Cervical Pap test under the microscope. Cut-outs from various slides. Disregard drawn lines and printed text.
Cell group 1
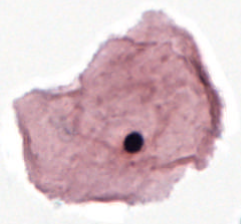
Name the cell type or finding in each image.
Superficial squamous cell(s).
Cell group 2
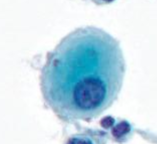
This shows squamous metaplasia.
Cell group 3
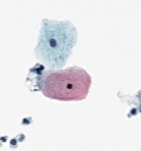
Interpretation: superficial squamous cell(s).
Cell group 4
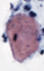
Read as superficial squamous cell(s).
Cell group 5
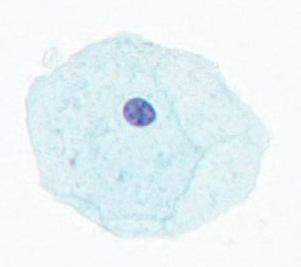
Interpretation: intermediate squamous cell(s).